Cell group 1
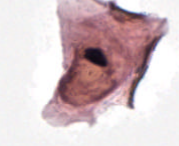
Papanicolaou-stained cervical cytology.
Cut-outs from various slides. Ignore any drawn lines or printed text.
Superficial squamous cell(s). Category: normal cellular component.
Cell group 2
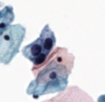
The finding here is LSIL.